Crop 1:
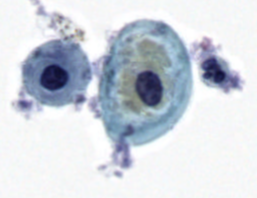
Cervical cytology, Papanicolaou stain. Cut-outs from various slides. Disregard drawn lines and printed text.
Seen here: parabasal cell(s) (category: normal cellular component).
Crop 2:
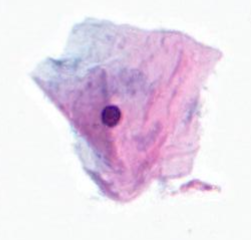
Seen here: superficial squamous cell(s) (category: normal cellular component).
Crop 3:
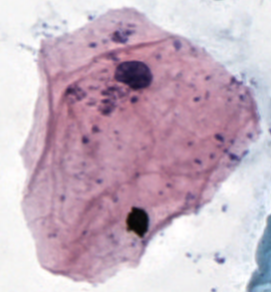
The finding here is superficial squamous cell(s).
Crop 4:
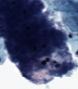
Seen here: Gardnerella vaginalis (shift in flora suggestive of bacterial vaginosis) (category: organism).
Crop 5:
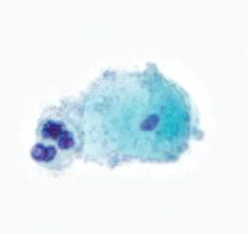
This shows superficial squamous cell(s).